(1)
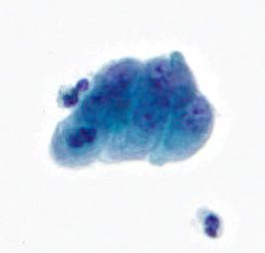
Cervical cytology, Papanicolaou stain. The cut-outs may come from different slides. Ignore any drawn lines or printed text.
{"finding": "endocervical cells with repair", "category": "non-neoplastic finding"}
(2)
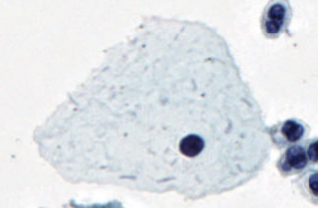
{"finding": "intermediate squamous cell(s)", "category": "normal cellular component"}
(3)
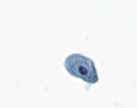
{"finding": "LSIL", "category": "epithelial cell abnormality, squamous"}
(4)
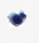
{"finding": "ASC-H", "category": "epithelial cell abnormality, squamous"}
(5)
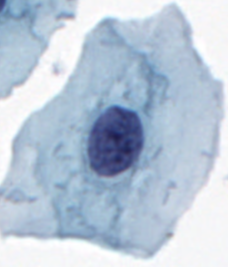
{"finding": "intermediate squamous cell(s)", "category": "normal cellular component"}
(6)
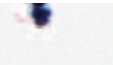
{"finding": "neutrophil(s)"}